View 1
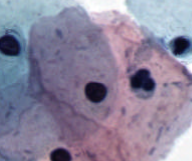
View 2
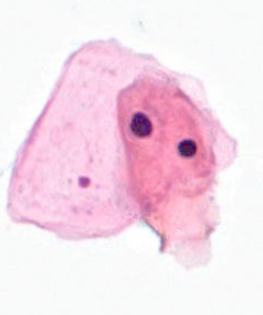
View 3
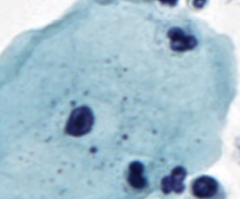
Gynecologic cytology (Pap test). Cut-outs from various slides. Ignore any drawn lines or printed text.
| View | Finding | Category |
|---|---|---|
| 1 | superficial squamous cell(s) | normal cellular component |
| 2 | superficial squamous cell(s) | normal cellular component |
| 3 | superficial squamous cell(s) | normal cellular component |